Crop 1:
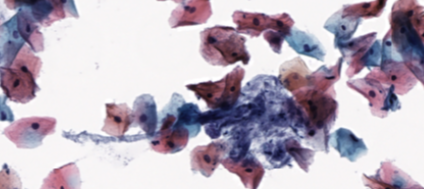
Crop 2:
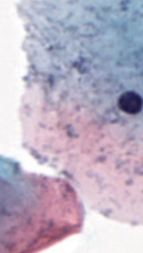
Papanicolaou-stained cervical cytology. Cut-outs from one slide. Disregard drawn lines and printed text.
Crop 1: Candida spp.
Crop 2: superficial squamous cell(s)